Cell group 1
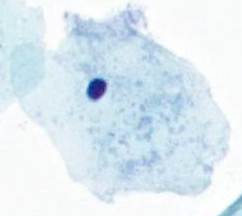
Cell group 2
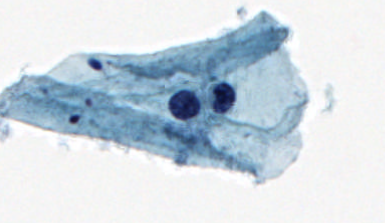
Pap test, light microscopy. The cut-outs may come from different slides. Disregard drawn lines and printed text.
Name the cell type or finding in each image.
Cell group 1: superficial squamous cell(s)
Cell group 2: intermediate squamous cell(s)